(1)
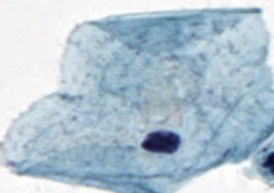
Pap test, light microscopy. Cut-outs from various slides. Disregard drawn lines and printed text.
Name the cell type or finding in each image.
Seen here: superficial squamous cell(s) (category: normal cellular component).
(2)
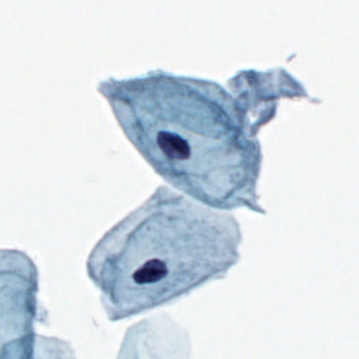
This shows intermediate squamous cell(s).
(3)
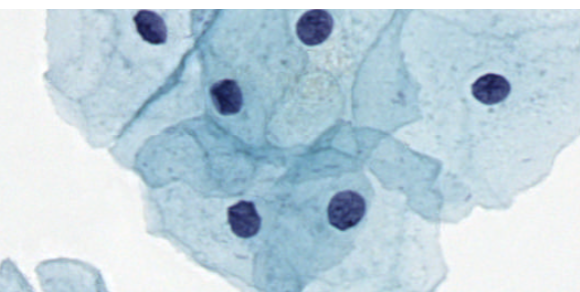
Seen here: intermediate squamous cell(s) (category: normal cellular component).
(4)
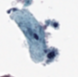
The finding here is superficial squamous cell(s).
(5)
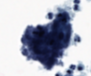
Interpretation: Gardnerella vaginalis.
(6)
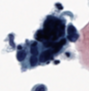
The finding here is endometrial cells.
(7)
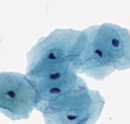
Intermediate squamous cell(s). Category: normal cellular component.
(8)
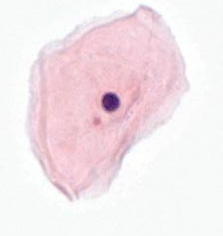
Superficial squamous cell(s). Category: normal cellular component.